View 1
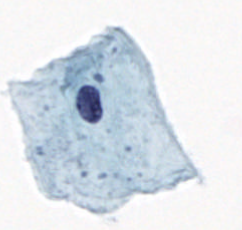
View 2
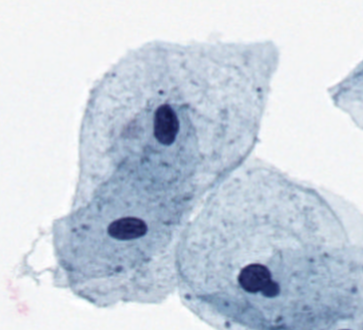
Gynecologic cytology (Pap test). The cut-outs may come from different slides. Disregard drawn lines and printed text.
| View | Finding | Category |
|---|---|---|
| 1 | intermediate squamous cell(s) | normal cellular component |
| 2 | superficial squamous cell(s) | normal cellular component |